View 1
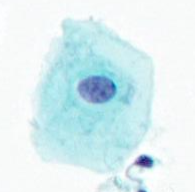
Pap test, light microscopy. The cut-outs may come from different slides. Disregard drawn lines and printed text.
Intermediate squamous cell(s). Category: normal cellular component.
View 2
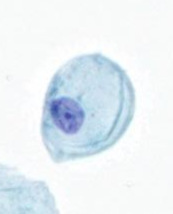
Intermediate squamous cell(s).